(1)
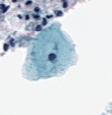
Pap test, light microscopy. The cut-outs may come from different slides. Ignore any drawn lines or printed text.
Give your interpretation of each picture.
Superficial squamous cell(s).
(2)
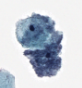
This shows Gardnerella vaginalis.
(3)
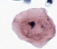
This shows superficial squamous cell(s).
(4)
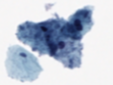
The finding here is Gardnerella vaginalis.
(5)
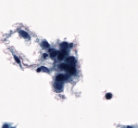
Read as squamous cell carcinoma (SCC).
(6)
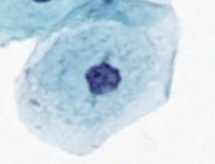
Intermediate squamous cell(s).
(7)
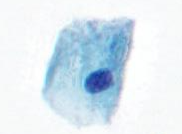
Interpretation: intermediate squamous cell(s).
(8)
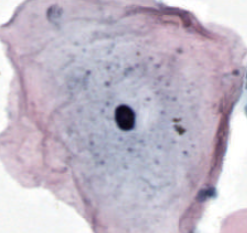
This shows superficial squamous cell(s).